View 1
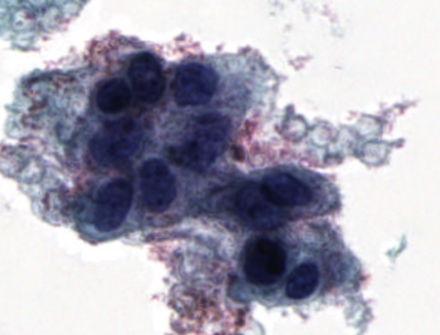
Pap test, light microscopy.
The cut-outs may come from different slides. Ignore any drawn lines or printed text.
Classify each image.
This shows squamous cell carcinoma (SCC).
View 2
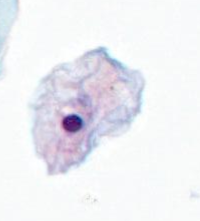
Superficial squamous cell(s). Category: normal cellular component.